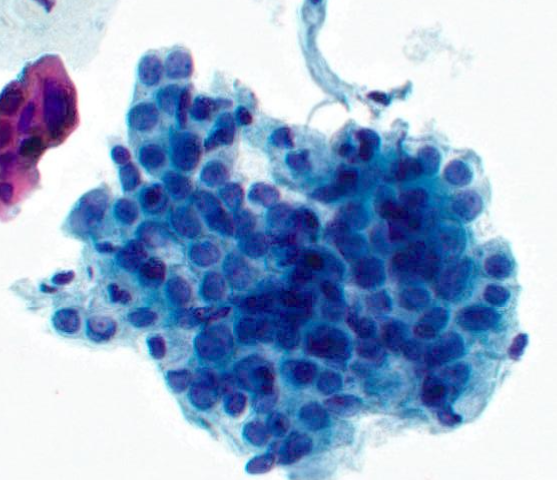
Papanicolaou-stained cervical cytology.
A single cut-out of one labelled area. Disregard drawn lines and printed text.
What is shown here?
Atypical glandular cells, favor neoplastic (AGC-FN). Category: epithelial cell abnormality, glandular.